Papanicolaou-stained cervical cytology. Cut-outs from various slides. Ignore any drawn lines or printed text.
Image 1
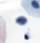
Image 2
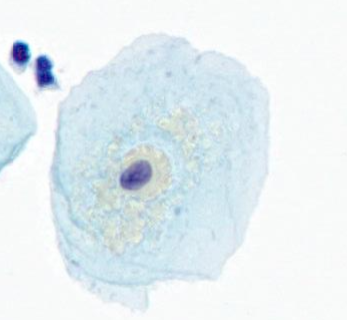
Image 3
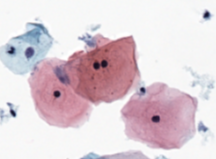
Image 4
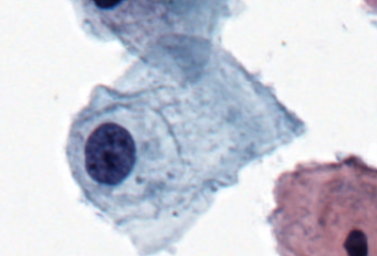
Image 1: Trichomonas vaginalis
Image 2: intermediate squamous cell(s)
Image 3: superficial squamous cell(s)
Image 4: intermediate squamous cell(s)